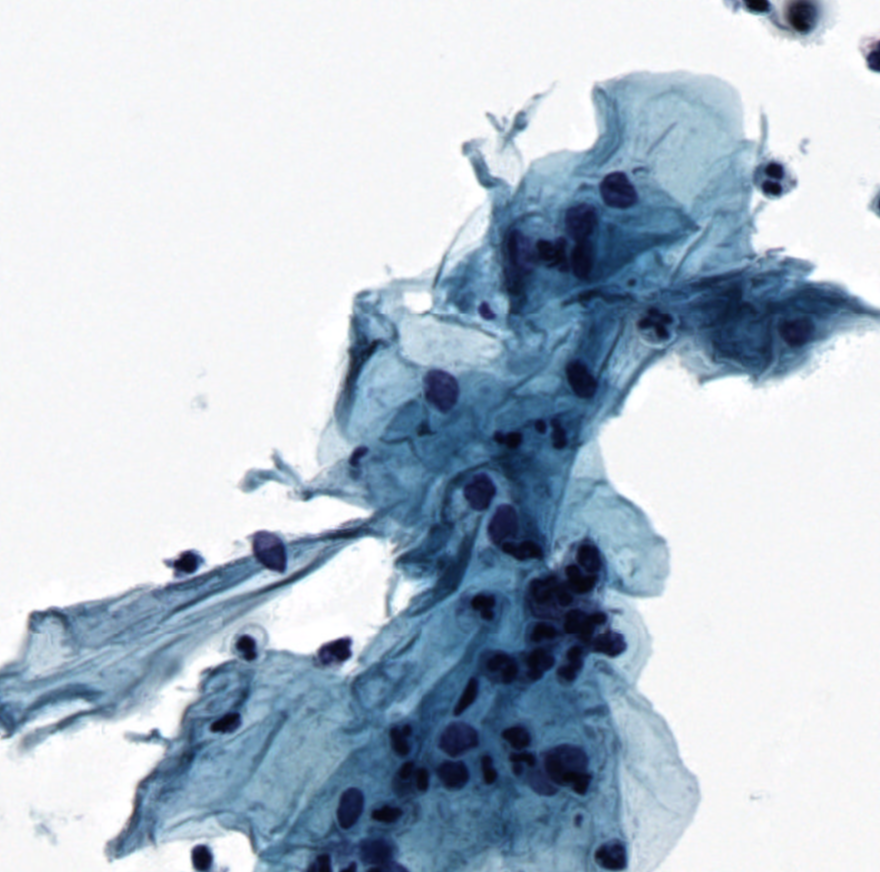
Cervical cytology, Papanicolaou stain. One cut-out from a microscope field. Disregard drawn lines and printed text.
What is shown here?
Read as squamous cell(s) with repair.